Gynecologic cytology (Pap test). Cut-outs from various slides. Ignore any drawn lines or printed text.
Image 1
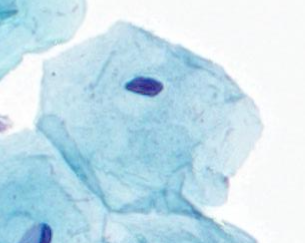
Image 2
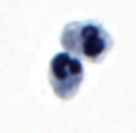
Image 1: intermediate squamous cell(s)
Image 2: neutrophil(s)